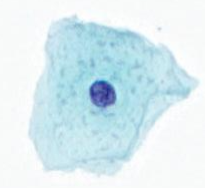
Cervical Pap test under the microscope.
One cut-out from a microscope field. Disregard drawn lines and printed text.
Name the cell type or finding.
Intermediate squamous cell(s). Category: normal cellular component.